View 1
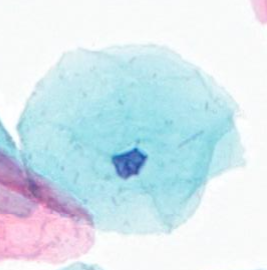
Pap test, light microscopy.
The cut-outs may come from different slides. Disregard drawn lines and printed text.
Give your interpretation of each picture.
This shows intermediate squamous cell(s).
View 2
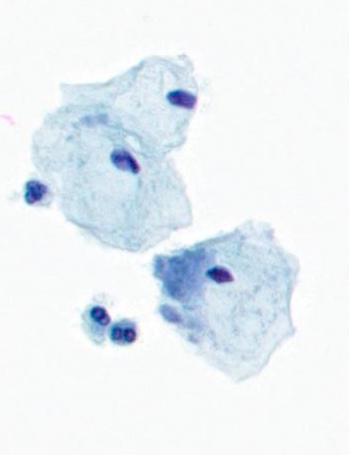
Superficial squamous cell(s).
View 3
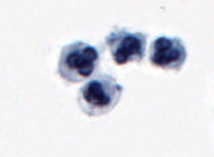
This shows neutrophil(s).
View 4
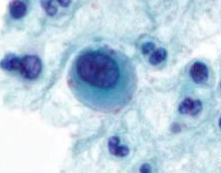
Interpretation: atypical squamous cells, cannot exclude HSIL (ASC-H).
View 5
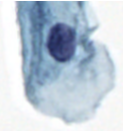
This shows intermediate squamous cell(s).